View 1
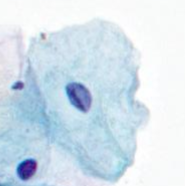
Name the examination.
Cervical cytology, Papanicolaou stain.
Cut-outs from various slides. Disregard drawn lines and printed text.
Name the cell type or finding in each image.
Read as intermediate squamous cell(s).
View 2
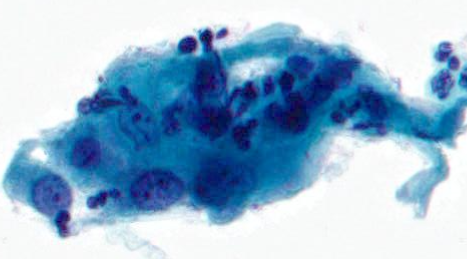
Read as endocervical cells with repair.
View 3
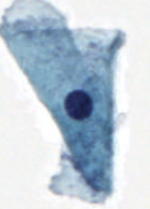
Read as intermediate squamous cell(s).